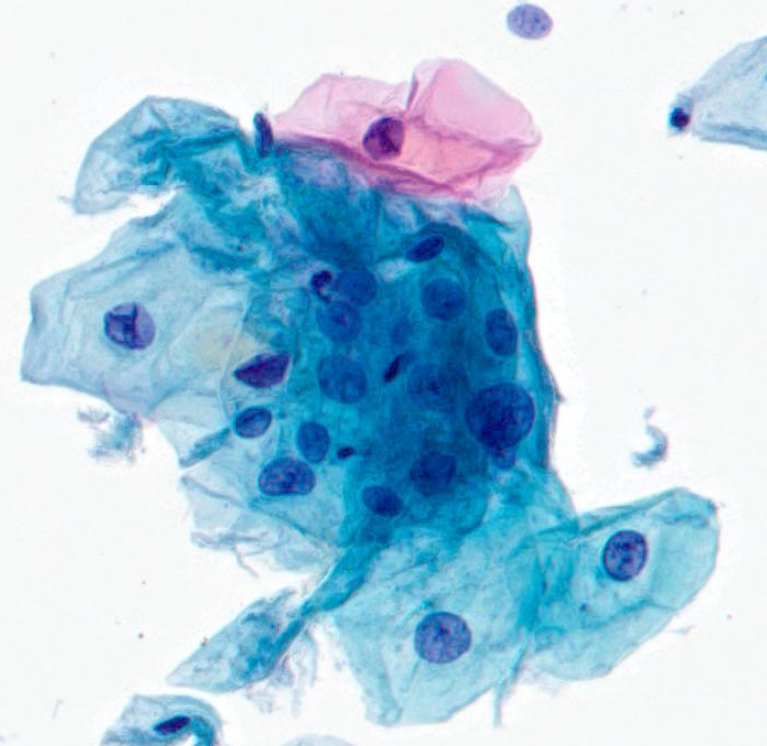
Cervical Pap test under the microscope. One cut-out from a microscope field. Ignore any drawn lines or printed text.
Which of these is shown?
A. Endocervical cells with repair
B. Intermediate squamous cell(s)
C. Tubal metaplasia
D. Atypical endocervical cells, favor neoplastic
B. Intermediate squamous cell(s)